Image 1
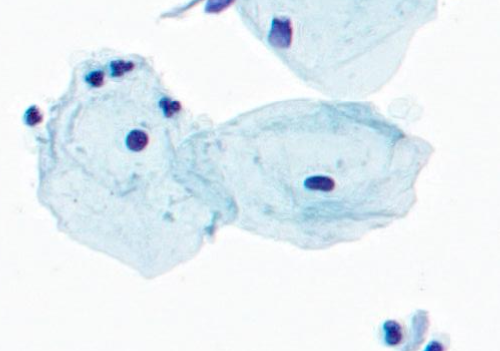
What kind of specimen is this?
Gynecologic cytology (Pap test).
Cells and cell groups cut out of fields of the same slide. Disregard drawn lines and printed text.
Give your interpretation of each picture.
The finding here is superficial squamous cell(s).
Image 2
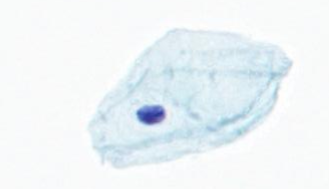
This shows intermediate squamous cell(s).
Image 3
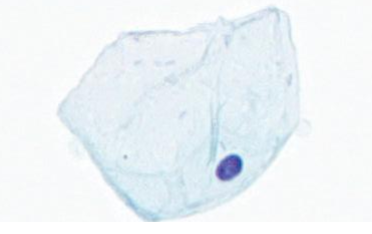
Read as superficial squamous cell(s).
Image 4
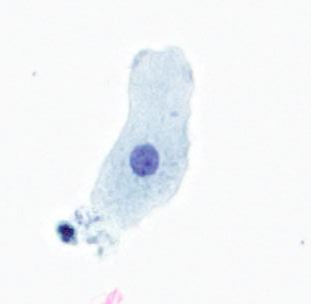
The finding here is intermediate squamous cell(s).
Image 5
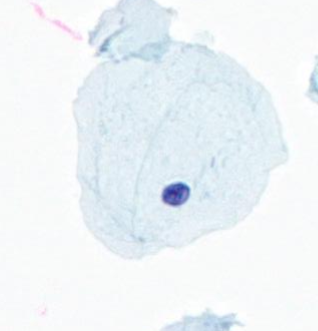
This shows superficial squamous cell(s).
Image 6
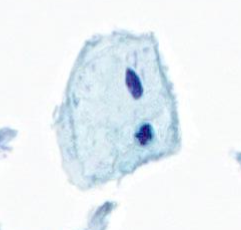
Superficial squamous cell(s).